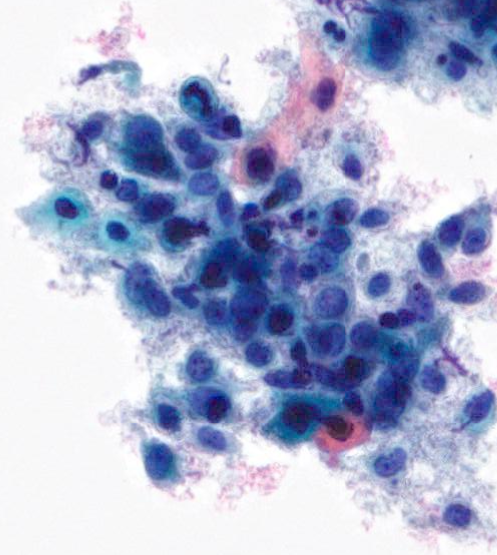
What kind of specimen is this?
Cervical Pap test under the microscope.
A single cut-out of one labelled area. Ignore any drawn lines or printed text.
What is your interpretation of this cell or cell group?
Interpretation: HSIL.